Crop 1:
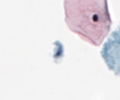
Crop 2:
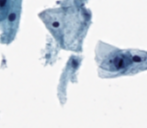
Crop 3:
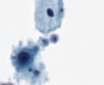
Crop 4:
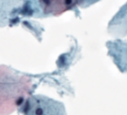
Gynecologic cytology (Pap test).
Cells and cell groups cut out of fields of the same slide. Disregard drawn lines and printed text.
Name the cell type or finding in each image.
Crop 1: Trichomonas vaginalis
Crop 2: Trichomonas vaginalis
Crop 3: Trichomonas vaginalis
Crop 4: Trichomonas vaginalis